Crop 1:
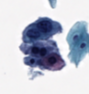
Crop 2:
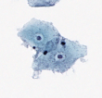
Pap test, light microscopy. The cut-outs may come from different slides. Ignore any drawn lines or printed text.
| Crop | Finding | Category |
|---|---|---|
| 1 | atypical squamous cells, cannot exclude HSIL (ASC-H) | epithelial cell abnormality, squamous |
| 2 | squamous cell(s) with a perinuclear halo | - |